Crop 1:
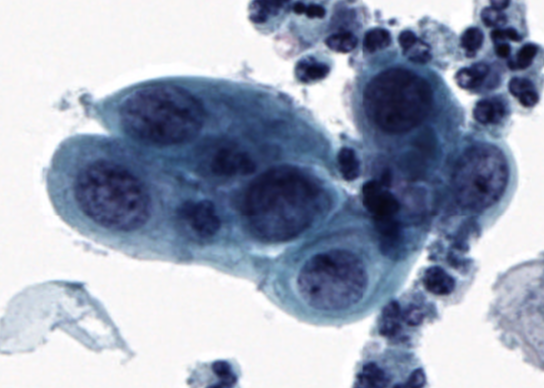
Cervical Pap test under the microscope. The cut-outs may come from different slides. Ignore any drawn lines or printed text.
Finding: squamous metaplasia
Category: non-neoplastic finding
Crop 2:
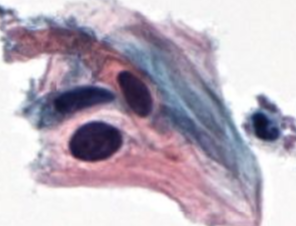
Finding: squamous cell carcinoma
Category: epithelial cell abnormality, squamous
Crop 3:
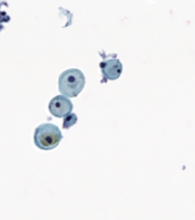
Finding: parabasal cell(s)
Category: normal cellular component
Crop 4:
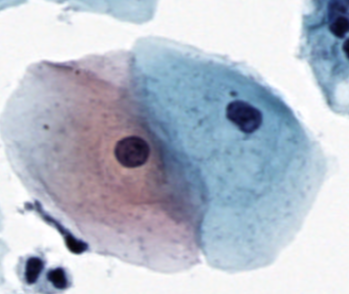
Finding: superficial squamous cell(s)
Category: normal cellular component
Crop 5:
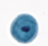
Finding: squamous metaplasia
Category: non-neoplastic finding